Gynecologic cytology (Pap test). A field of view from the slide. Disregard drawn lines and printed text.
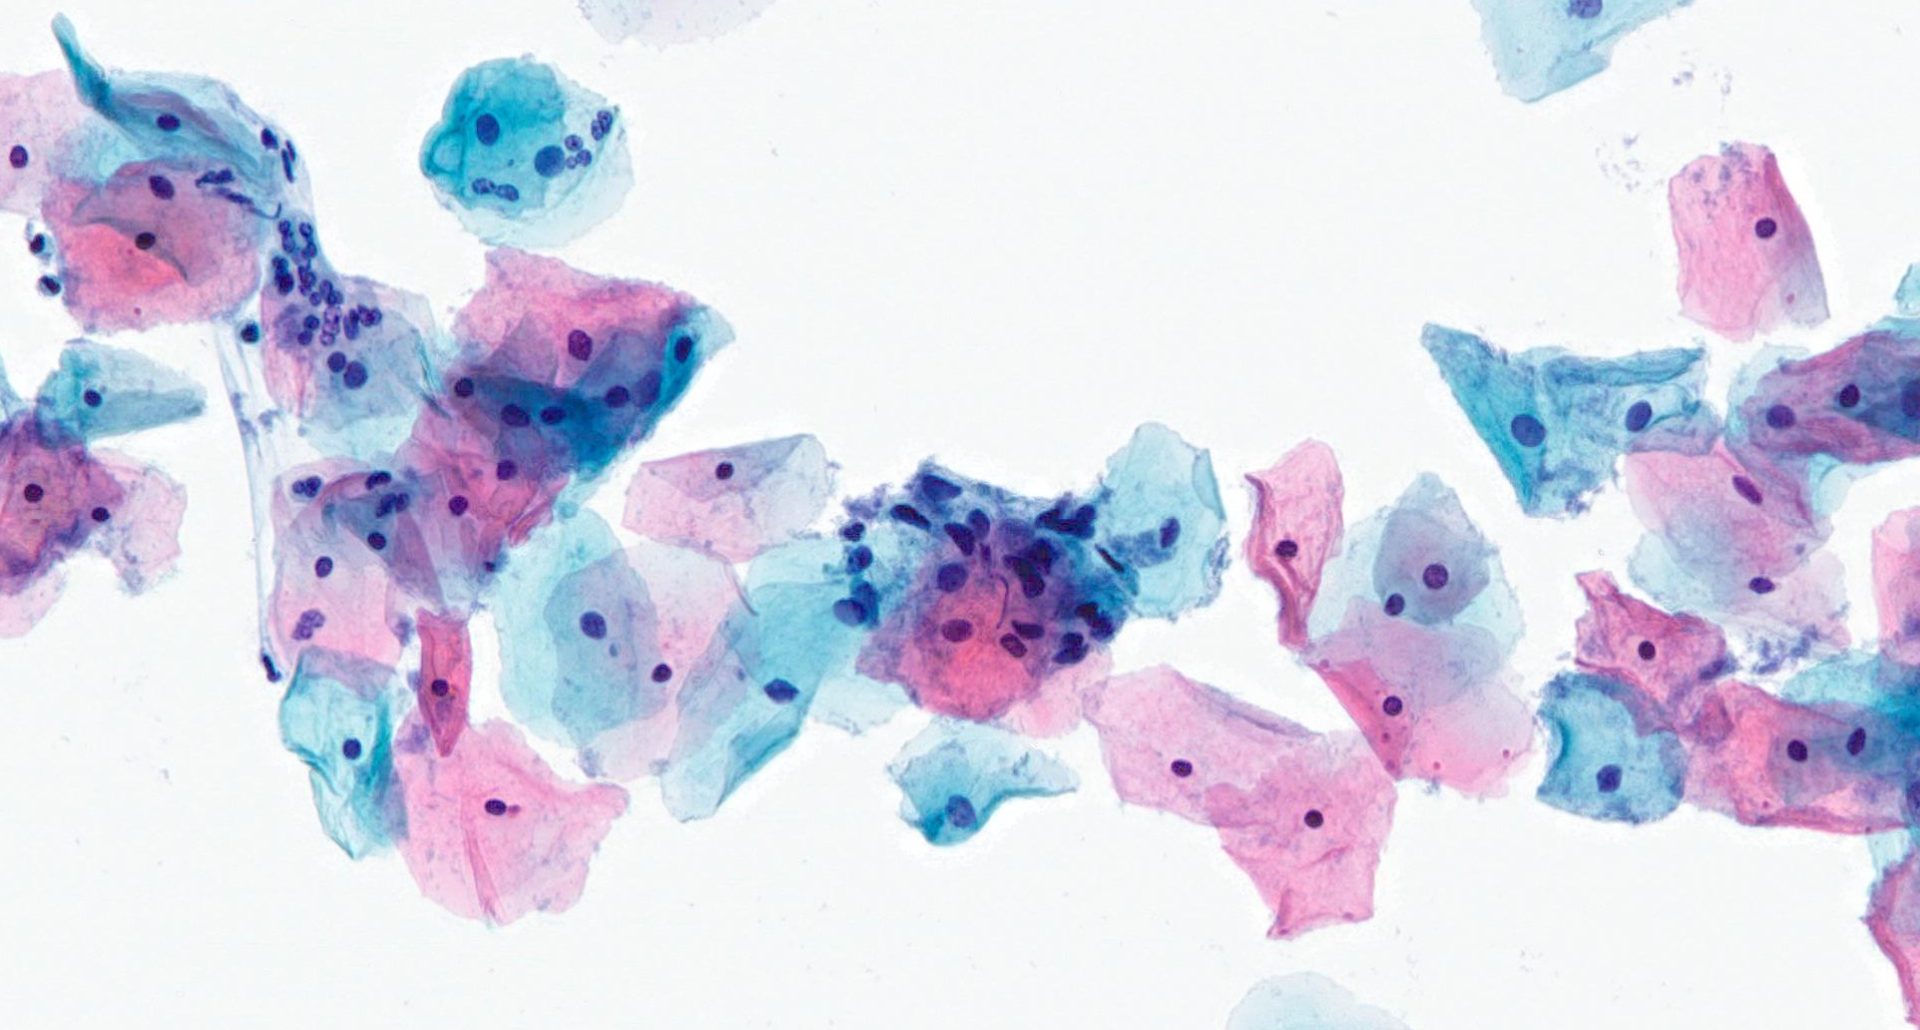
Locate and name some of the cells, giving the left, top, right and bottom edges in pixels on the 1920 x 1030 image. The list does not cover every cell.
- left=253, top=647, right=641, bottom=931: superficial squamous cell(s)
- left=399, top=40, right=647, bottom=259: intermediate squamous cell(s)
- left=1076, top=654, right=1446, bottom=940: superficial squamous cell(s)
- left=1385, top=311, right=1744, bottom=516: intermediate squamous cell(s)